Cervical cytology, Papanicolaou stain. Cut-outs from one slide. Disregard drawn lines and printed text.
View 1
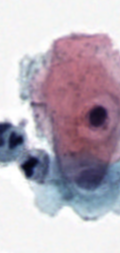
The finding here is superficial squamous cell(s).
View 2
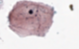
The finding here is superficial squamous cell(s).
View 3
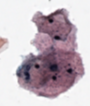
This shows superficial squamous cell(s).
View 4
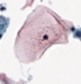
Superficial squamous cell(s). Category: normal cellular component.
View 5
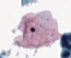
Superficial squamous cell(s).